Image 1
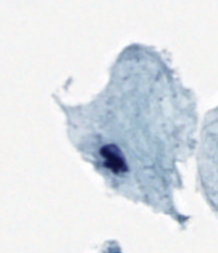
Pap test, light microscopy.
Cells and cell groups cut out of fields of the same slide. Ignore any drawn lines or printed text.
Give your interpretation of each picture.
Interpretation: superficial squamous cell(s).
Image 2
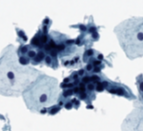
Parabasal cell(s). Category: normal cellular component.
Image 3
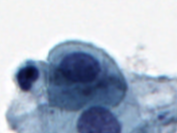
Parabasal cell(s).